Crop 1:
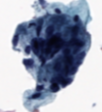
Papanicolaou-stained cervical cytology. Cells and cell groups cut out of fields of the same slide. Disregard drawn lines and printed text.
Interpretation: endocervical glandular cell(s).
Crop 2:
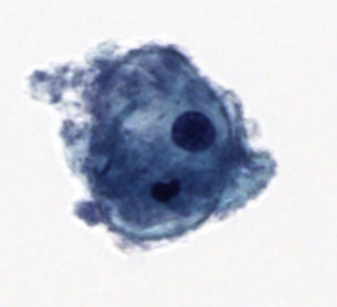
The finding here is ASC-US.
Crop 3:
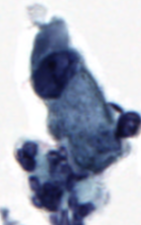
Read as ASC-US.
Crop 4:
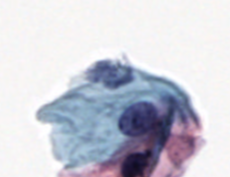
ASC-US. Category: epithelial cell abnormality, squamous.
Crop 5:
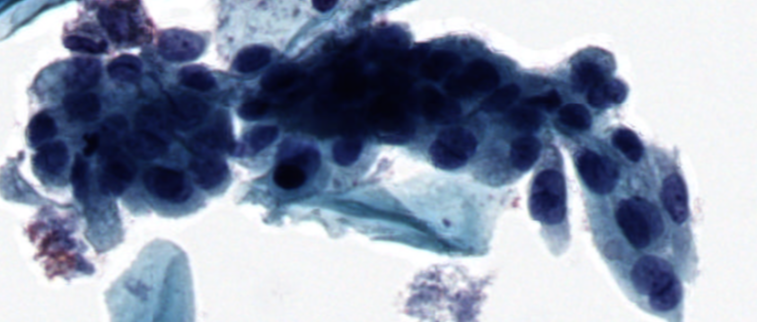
The finding here is endocervical glandular cell(s).
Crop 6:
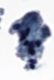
Endocervical glandular cell(s). Category: normal cellular component.
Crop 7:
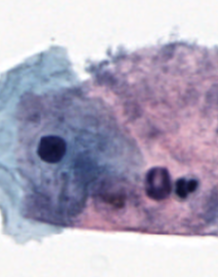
Seen here: Gardnerella vaginalis (category: organism).
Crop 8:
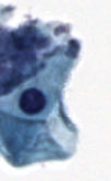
Seen here: intermediate squamous cell(s) (category: normal cellular component).